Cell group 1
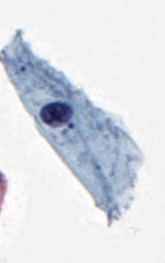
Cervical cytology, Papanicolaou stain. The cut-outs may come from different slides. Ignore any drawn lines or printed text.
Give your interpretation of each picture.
Interpretation: intermediate squamous cell(s).
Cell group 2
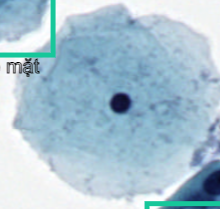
Interpretation: superficial squamous cell(s).